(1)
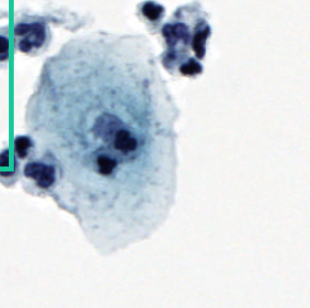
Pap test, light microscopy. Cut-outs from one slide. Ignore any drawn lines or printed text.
Intermediate squamous cell(s). Category: normal cellular component.
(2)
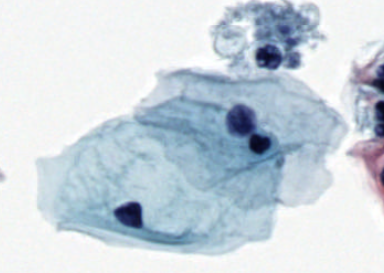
Read as intermediate squamous cell(s).
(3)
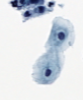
Interpretation: intermediate squamous cell(s).